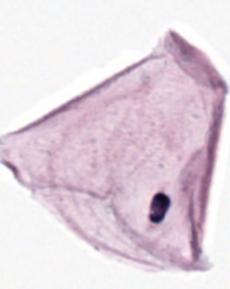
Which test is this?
Papanicolaou-stained cervical cytology.
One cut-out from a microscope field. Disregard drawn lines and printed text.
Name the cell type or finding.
Superficial squamous cell(s).